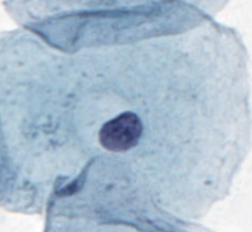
Gynecologic cytology (Pap test).
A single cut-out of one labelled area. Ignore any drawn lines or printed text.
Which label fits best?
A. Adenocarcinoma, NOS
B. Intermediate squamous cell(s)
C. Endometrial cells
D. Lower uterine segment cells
B. Intermediate squamous cell(s)